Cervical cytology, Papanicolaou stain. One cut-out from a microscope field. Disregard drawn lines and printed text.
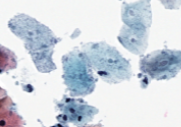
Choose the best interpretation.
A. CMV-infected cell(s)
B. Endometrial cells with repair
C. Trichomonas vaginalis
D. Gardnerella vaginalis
D. Gardnerella vaginalis